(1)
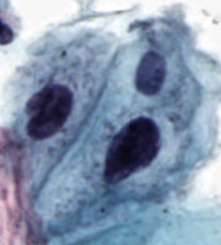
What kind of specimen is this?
Pap test, light microscopy.
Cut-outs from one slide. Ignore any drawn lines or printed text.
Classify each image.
This shows low-grade squamous intraepithelial lesion (LSIL).
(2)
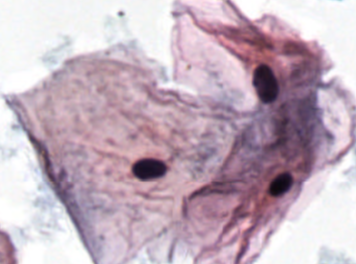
The finding here is superficial squamous cell(s).
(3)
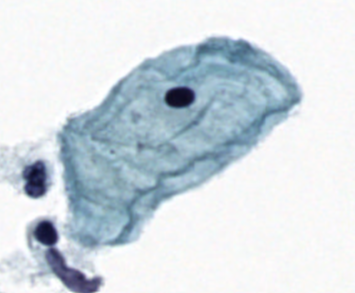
Seen here: superficial squamous cell(s) (category: normal cellular component).
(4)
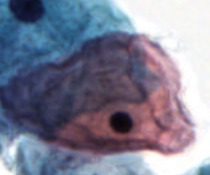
Superficial squamous cell(s). Category: normal cellular component.
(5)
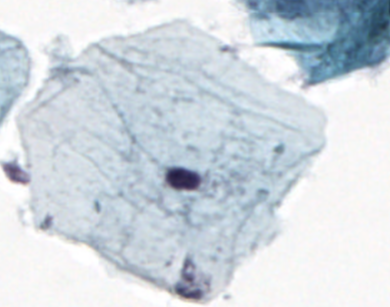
Superficial squamous cell(s).
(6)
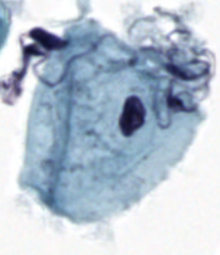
The finding here is superficial squamous cell(s).
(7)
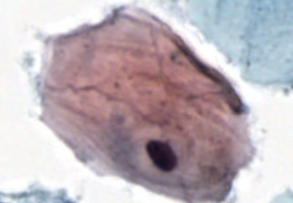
Read as superficial squamous cell(s).
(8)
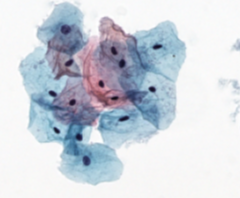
Superficial squamous cell(s). Category: normal cellular component.